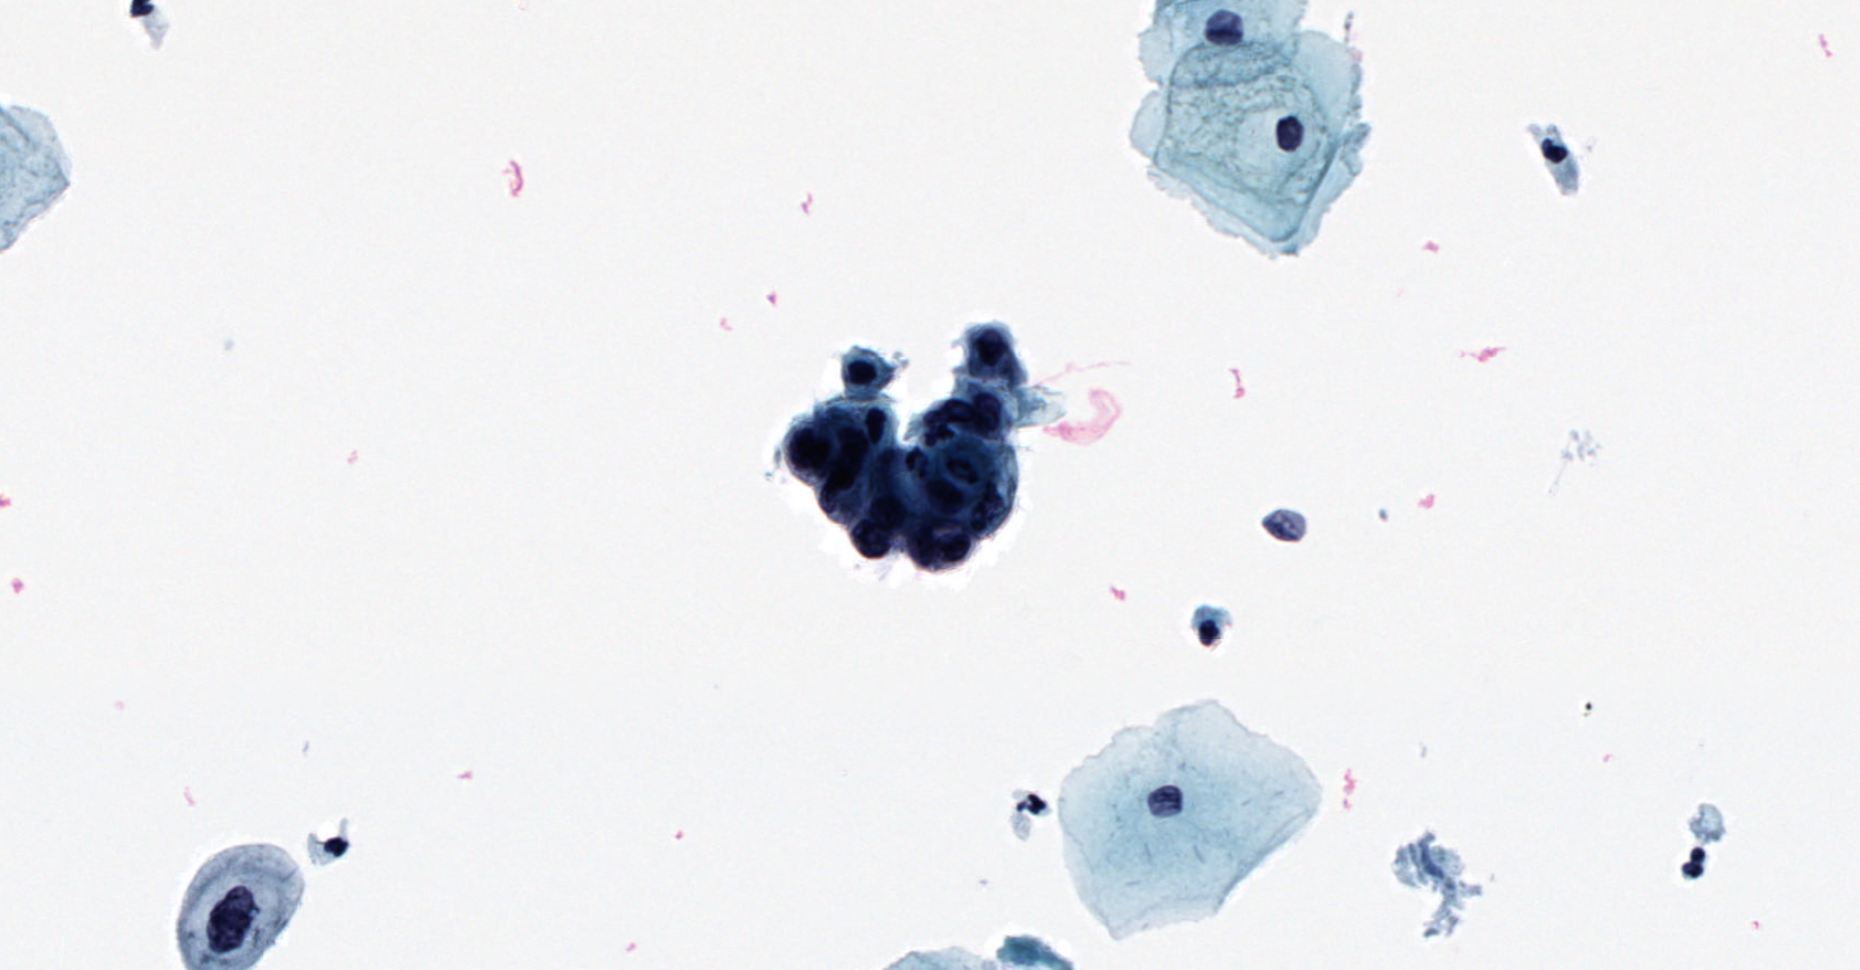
Gynecologic cytology (Pap test).
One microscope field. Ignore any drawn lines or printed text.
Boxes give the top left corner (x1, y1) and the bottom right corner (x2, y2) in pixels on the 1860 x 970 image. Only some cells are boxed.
HSIL at x1=718, y1=309, x2=1148, y2=641